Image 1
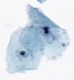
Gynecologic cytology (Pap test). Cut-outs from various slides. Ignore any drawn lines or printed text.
This shows superficial squamous cell(s).
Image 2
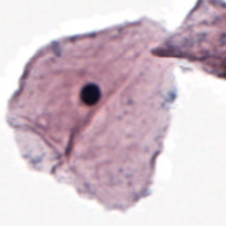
Superficial squamous cell(s).
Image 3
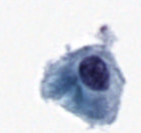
Interpretation: intermediate squamous cell(s).
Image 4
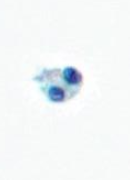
Interpretation: neutrophil(s).